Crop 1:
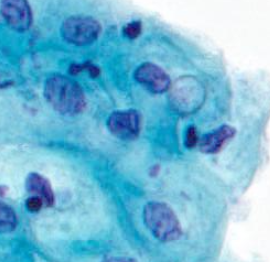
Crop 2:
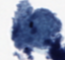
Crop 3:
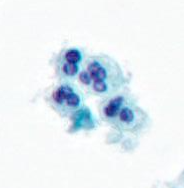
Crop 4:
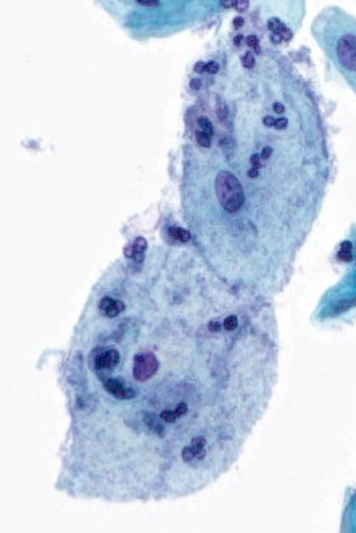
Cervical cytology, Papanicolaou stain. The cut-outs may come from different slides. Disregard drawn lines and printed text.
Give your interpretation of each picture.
Crop 1: atypical squamous cells of undetermined significance (ASC-US)
Crop 2: shift in flora suggestive of bacterial vaginosis
Crop 3: polymorphonuclear neutrophil(s)
Crop 4: shift in flora suggestive of bacterial vaginosis